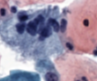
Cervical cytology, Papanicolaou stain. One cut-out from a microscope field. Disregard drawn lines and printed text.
This shows endocervical glandular cell(s).